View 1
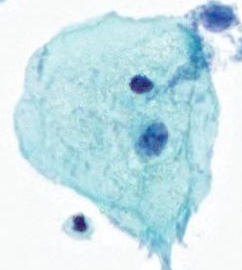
Cervical cytology, Papanicolaou stain.
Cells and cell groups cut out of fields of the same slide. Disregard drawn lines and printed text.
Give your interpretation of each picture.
The finding here is superficial squamous cell(s).
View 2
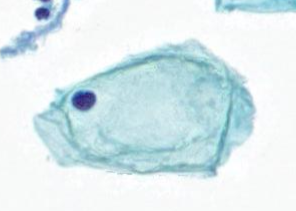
The finding here is superficial squamous cell(s).
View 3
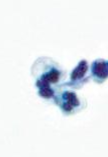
Interpretation: neutrophil(s).
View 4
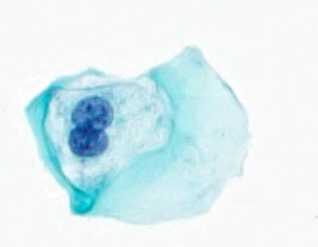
Seen here: LSIL (category: epithelial cell abnormality, squamous).
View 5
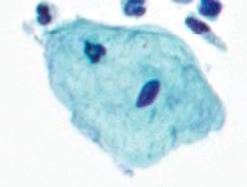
Superficial squamous cell(s).
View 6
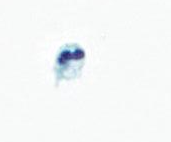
This shows neutrophil(s).